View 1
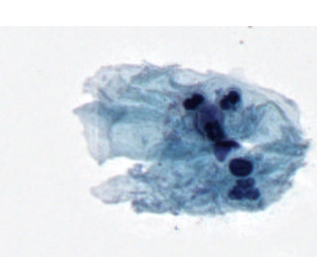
Gynecologic cytology (Pap test).
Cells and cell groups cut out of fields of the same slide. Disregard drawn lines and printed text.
Finding: intermediate squamous cell(s)
Category: normal cellular component
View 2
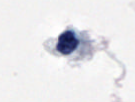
Finding: polymorphonuclear neutrophil(s)
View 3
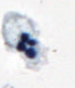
Finding: polymorphonuclear neutrophil(s)
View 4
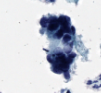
Finding: atypical glandular cells, NOS
Category: epithelial cell abnormality, glandular
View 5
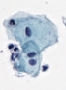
Finding: intermediate squamous cell(s)
Category: normal cellular component